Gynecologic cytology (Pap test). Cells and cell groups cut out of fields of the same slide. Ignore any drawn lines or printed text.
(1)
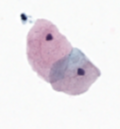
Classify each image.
Read as superficial squamous cell(s).
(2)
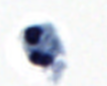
Neutrophil(s).
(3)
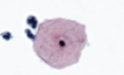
This shows superficial squamous cell(s).
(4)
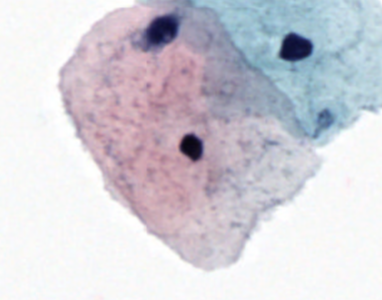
This shows superficial squamous cell(s).
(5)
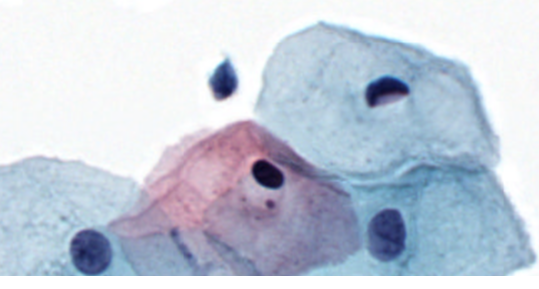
The finding here is superficial squamous cell(s).